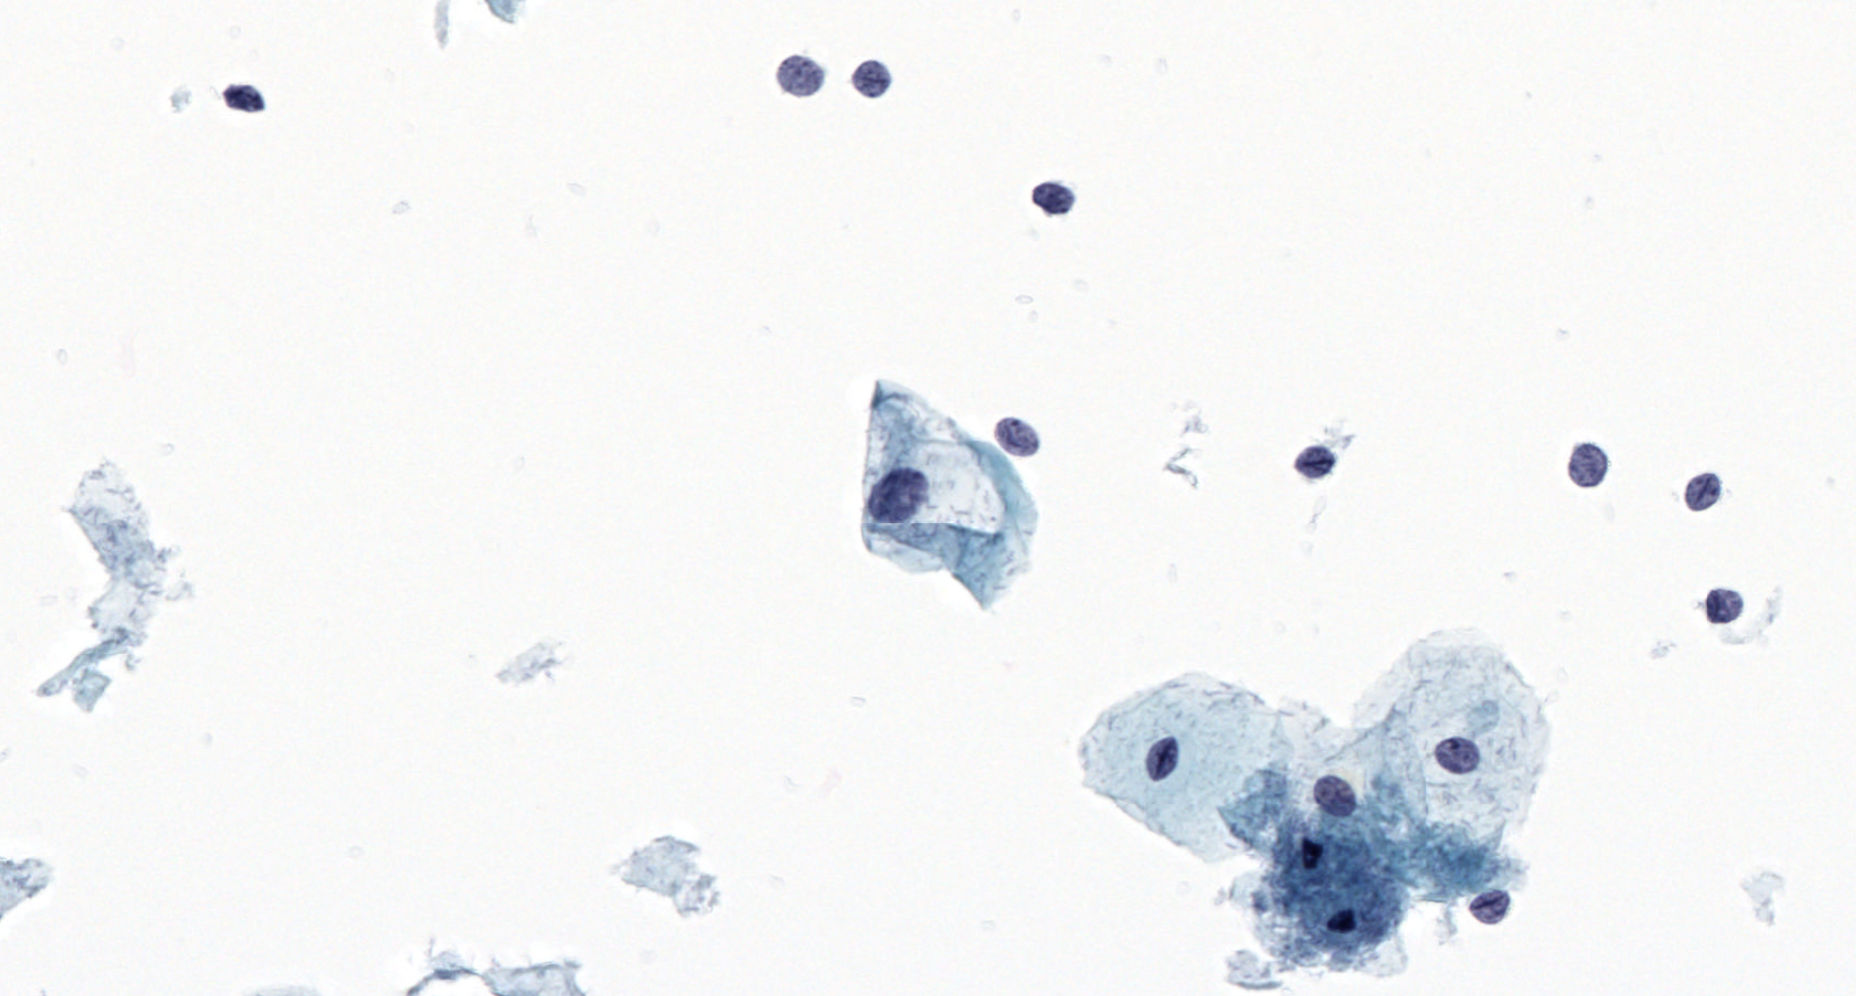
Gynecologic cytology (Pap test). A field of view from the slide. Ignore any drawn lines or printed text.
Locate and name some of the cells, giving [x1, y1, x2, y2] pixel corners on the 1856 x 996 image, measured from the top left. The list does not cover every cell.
Low-grade squamous intraepithelial lesion (LSIL) at [796, 318, 1072, 644]
Intermediate squamous cell(s) at [1055, 576, 1576, 996]